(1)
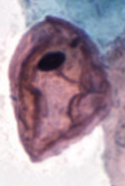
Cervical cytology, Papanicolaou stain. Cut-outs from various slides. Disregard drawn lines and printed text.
Finding: superficial squamous cell(s)
Category: normal cellular component
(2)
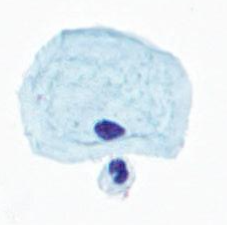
Finding: intermediate squamous cell(s)
Category: normal cellular component
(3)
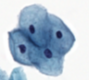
Finding: intermediate squamous cell(s)
Category: normal cellular component
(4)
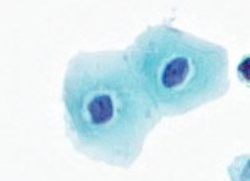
Finding: squamous metaplasia
Category: non-neoplastic finding
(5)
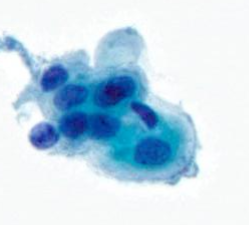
Finding: basal cell(s)
Category: normal cellular component
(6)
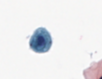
Finding: parabasal cell(s)
Category: normal cellular component